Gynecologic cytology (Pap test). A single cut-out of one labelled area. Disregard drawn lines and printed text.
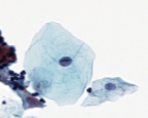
Read as intermediate squamous cell(s).